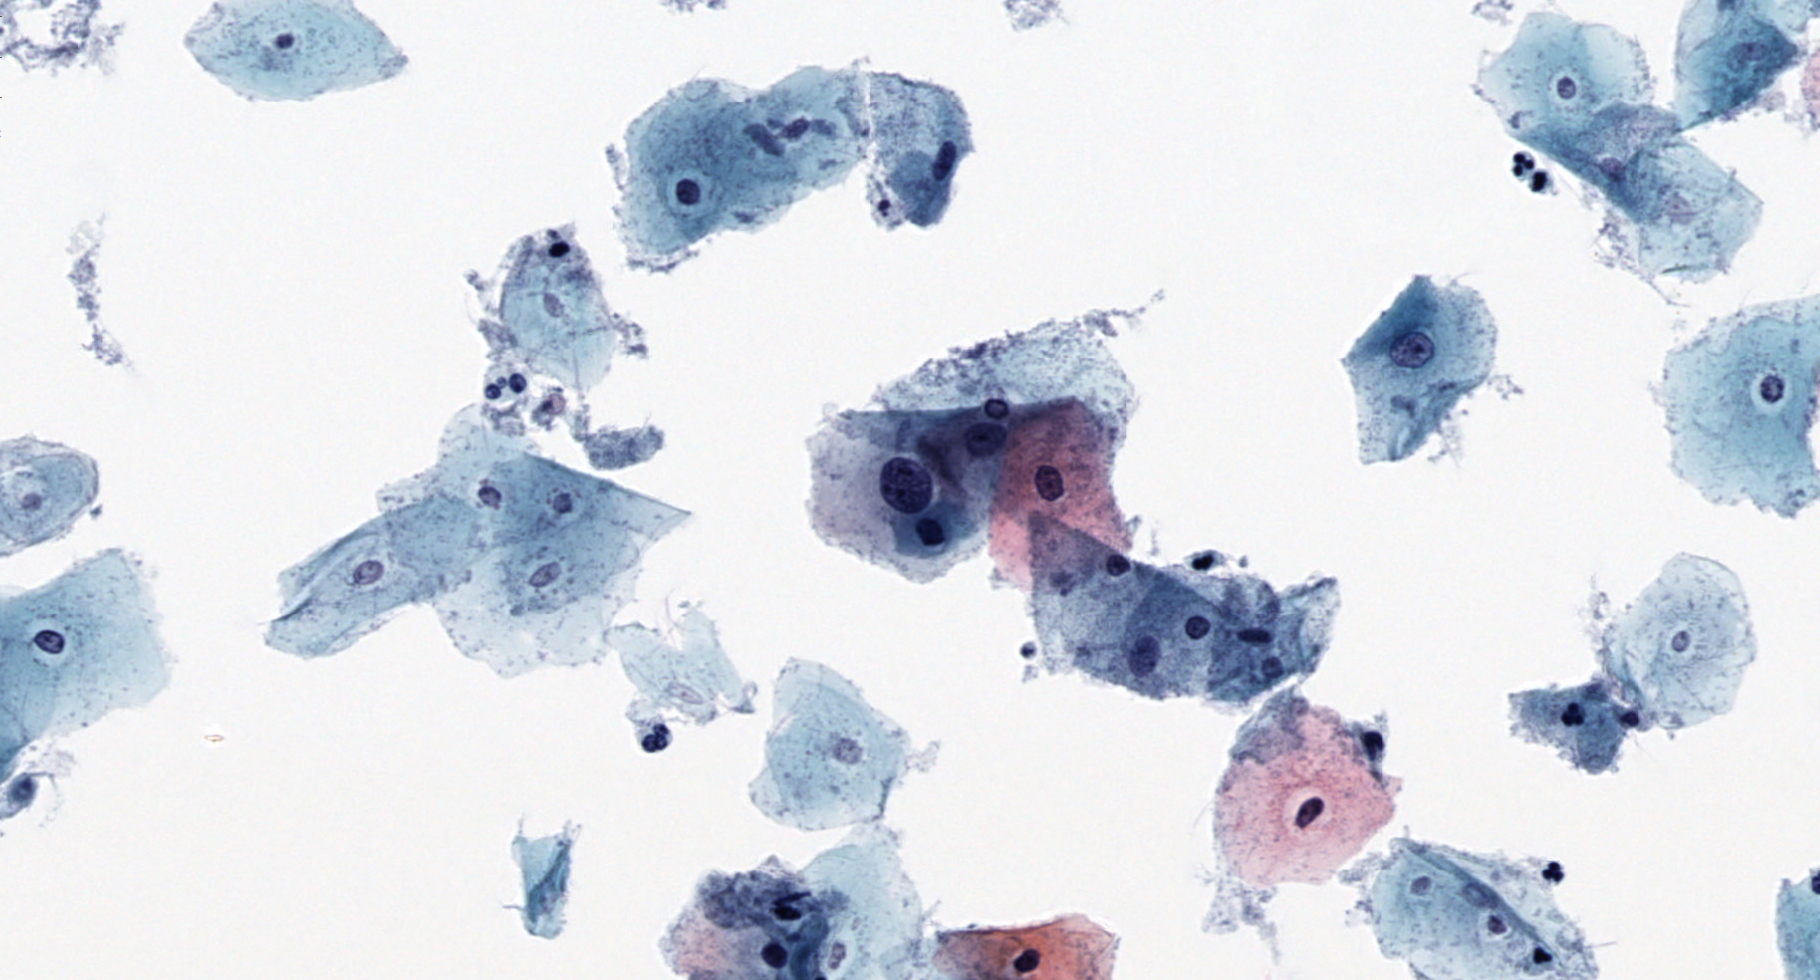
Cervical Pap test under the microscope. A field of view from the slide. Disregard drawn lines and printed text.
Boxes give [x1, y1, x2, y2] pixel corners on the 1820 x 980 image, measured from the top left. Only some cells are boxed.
Atypical squamous cells of undetermined significance (ASC-US) at [752, 342, 1071, 628]
Squamous cell(s) with a perinuclear halo at [1121, 654, 1493, 958]